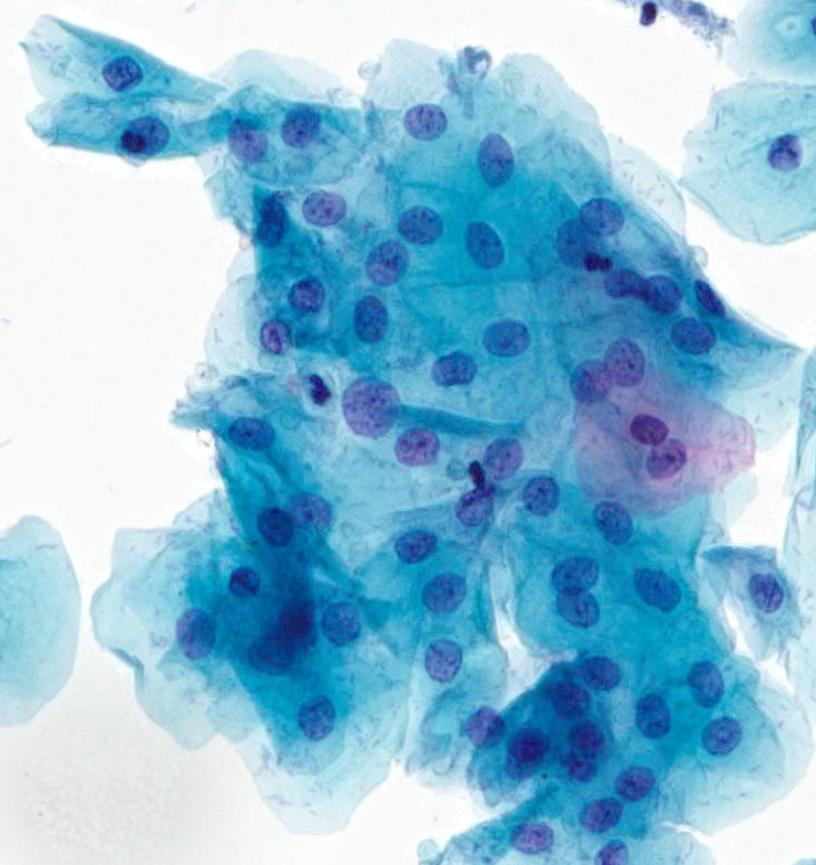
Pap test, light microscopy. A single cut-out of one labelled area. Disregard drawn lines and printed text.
Finding: intermediate squamous cell(s)
Category: normal cellular component